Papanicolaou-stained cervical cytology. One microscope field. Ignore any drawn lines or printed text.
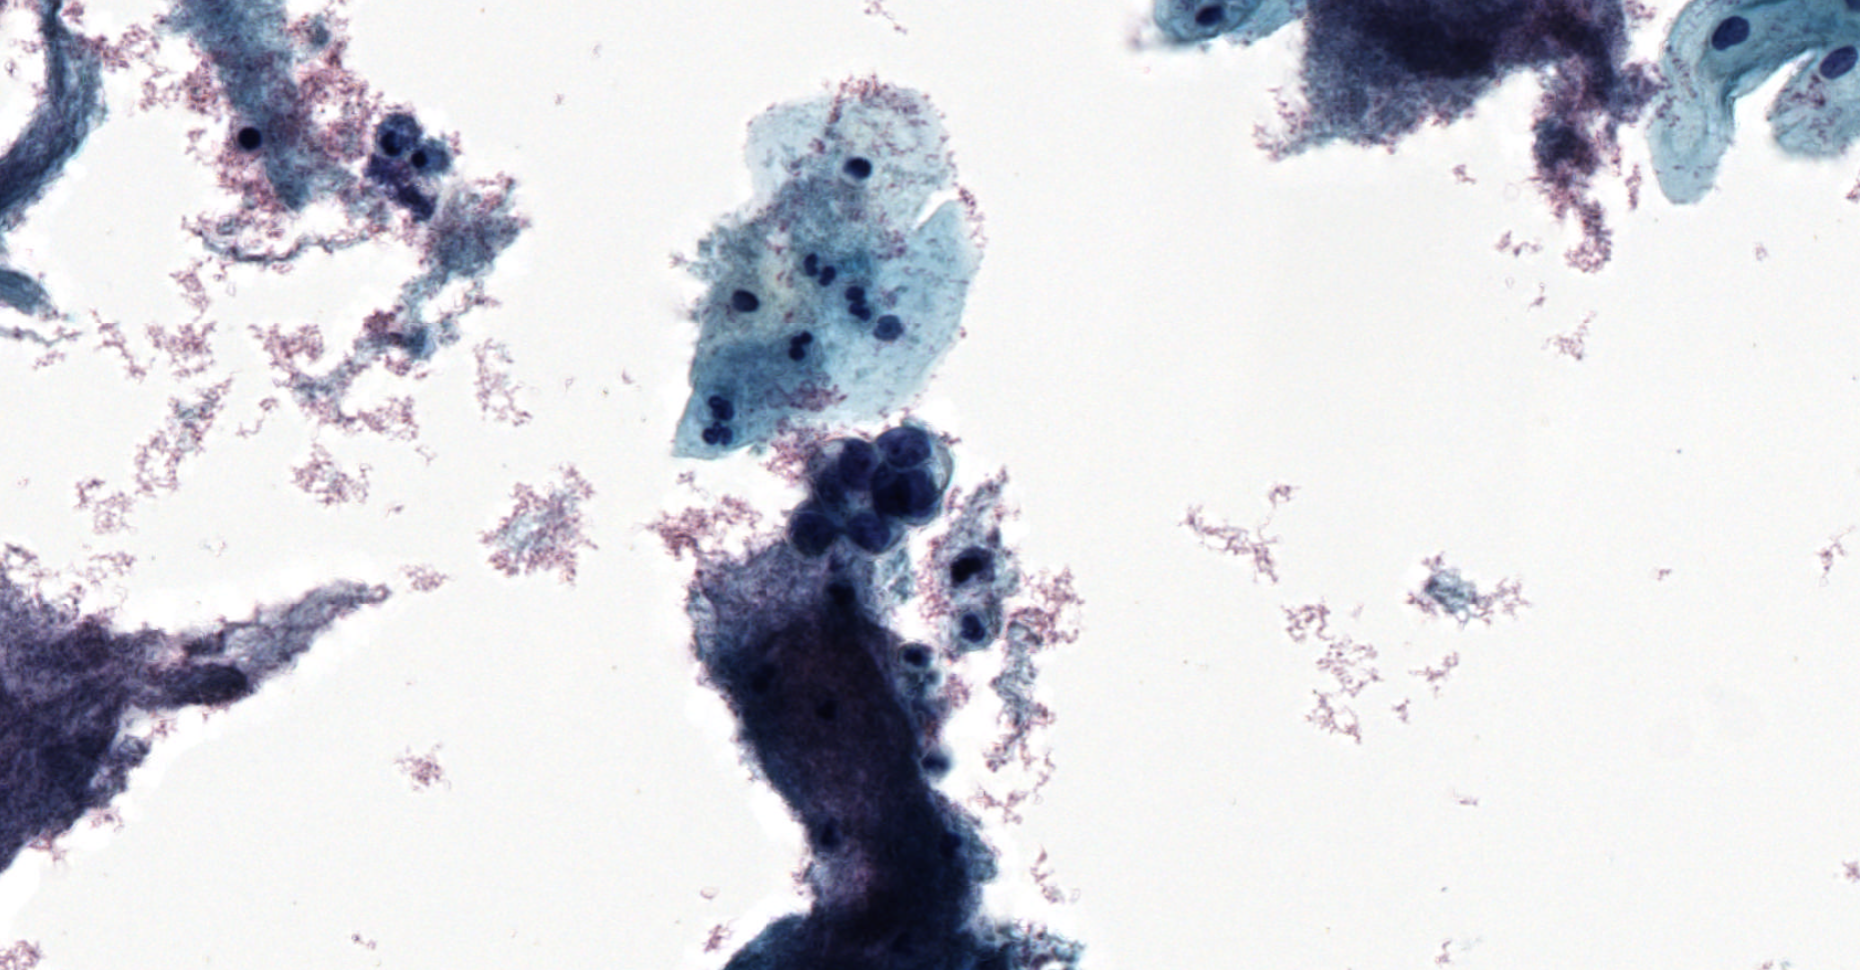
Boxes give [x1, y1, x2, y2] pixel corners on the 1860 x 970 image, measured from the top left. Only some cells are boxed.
Intermediate squamous cell(s) at [168, 11, 346, 227]
Intermediate squamous cell(s) at [669, 64, 1176, 396]
Endocervical adenocarcinoma at [758, 410, 1062, 604]
Intermediate squamous cell(s) at [1637, 0, 1853, 270]